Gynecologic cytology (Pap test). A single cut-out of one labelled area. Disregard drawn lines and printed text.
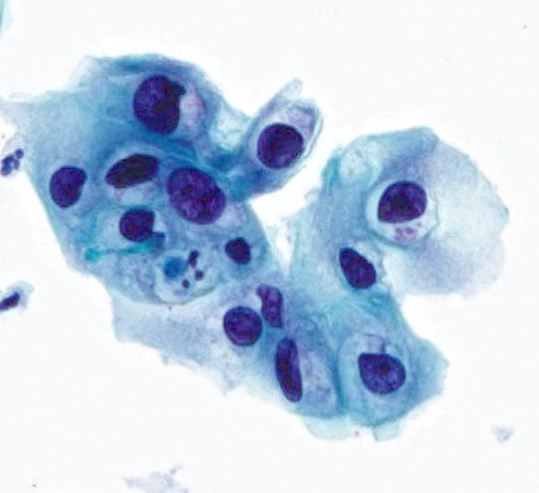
The finding here is low-grade squamous intraepithelial lesion (LSIL).